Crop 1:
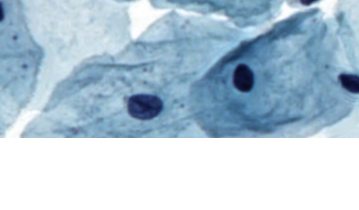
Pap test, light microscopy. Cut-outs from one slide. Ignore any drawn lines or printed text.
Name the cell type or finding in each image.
The finding here is intermediate squamous cell(s).
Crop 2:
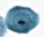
The finding here is squamous metaplasia.
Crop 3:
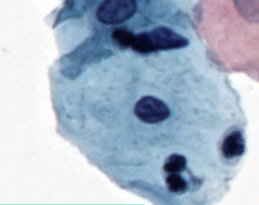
This shows intermediate squamous cell(s).
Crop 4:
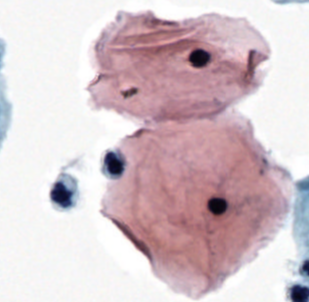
Read as superficial squamous cell(s).
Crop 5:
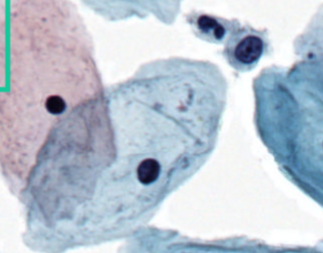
Read as superficial squamous cell(s).
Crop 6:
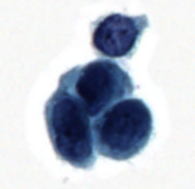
The finding here is atypical glandular cells, favor neoplastic (AGC-FN).
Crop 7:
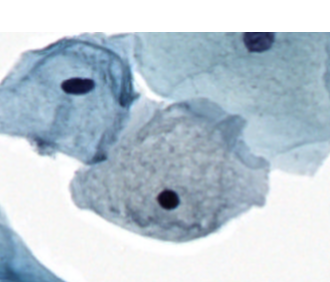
Seen here: superficial squamous cell(s) (category: normal cellular component).
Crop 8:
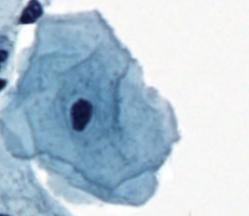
Intermediate squamous cell(s). Category: normal cellular component.